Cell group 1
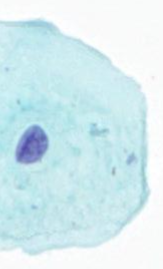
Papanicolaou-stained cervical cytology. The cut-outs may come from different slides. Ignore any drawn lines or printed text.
Seen here: intermediate squamous cell(s) (category: normal cellular component).
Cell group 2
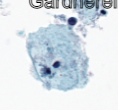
Read as Gardnerella vaginalis (shift in flora suggestive of bacterial vaginosis).
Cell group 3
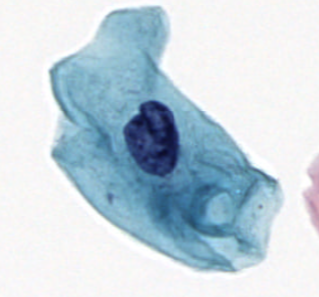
ASC-US.
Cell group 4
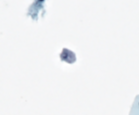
Trichomonas vaginalis.
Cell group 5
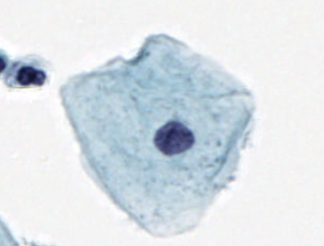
This shows intermediate squamous cell(s).